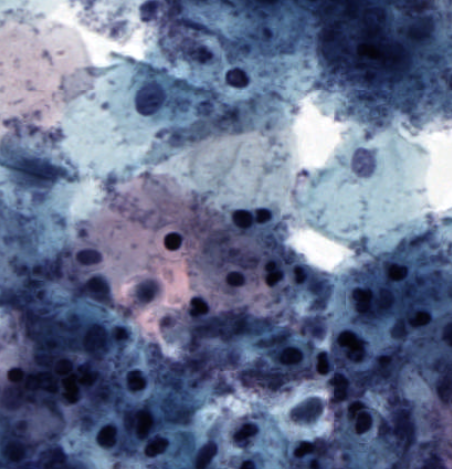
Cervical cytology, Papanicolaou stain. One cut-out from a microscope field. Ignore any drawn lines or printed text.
Interpretation: Gardnerella vaginalis (shift in flora suggestive of bacterial vaginosis).